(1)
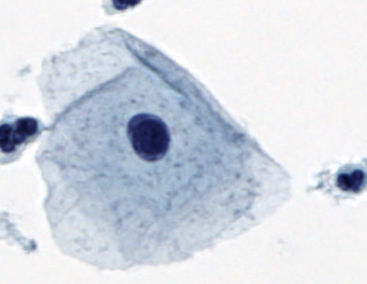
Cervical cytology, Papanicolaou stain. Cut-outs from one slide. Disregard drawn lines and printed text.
This shows intermediate squamous cell(s).
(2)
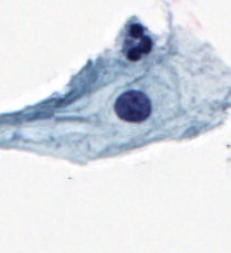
Interpretation: intermediate squamous cell(s).
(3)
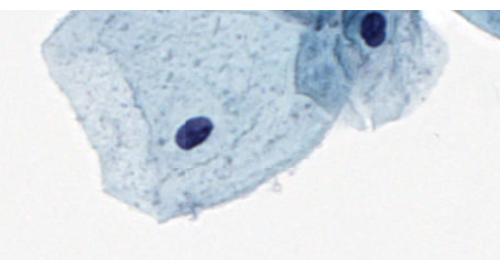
The finding here is intermediate squamous cell(s).